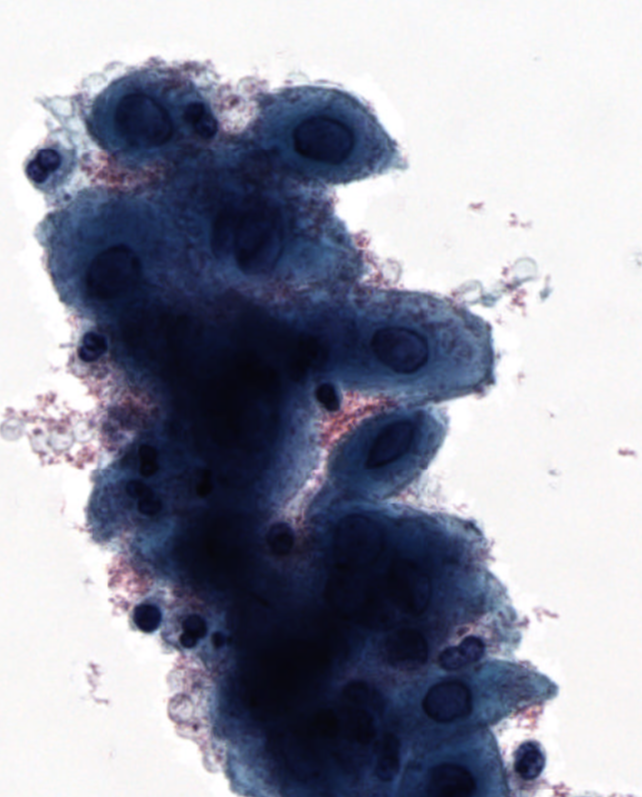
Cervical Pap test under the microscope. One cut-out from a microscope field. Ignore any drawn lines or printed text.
Finding: cell(s) infected with herpes simplex virus (HSV)
Category: organism